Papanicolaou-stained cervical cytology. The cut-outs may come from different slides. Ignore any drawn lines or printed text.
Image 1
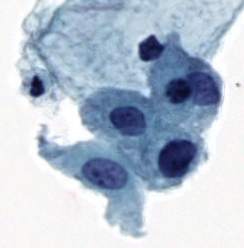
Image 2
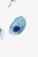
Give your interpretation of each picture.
Image 1: squamous metaplasia
Image 2: parabasal cell(s)